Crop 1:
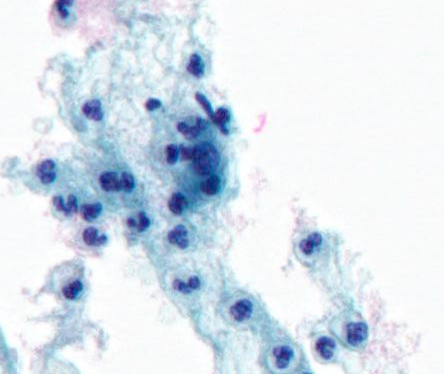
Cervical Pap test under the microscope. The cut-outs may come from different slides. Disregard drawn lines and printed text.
Read as neutrophil(s).
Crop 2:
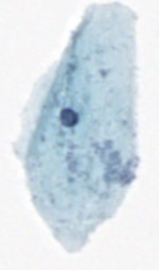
Seen here: superficial squamous cell(s) (category: normal cellular component).
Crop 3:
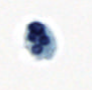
This shows neutrophil(s).